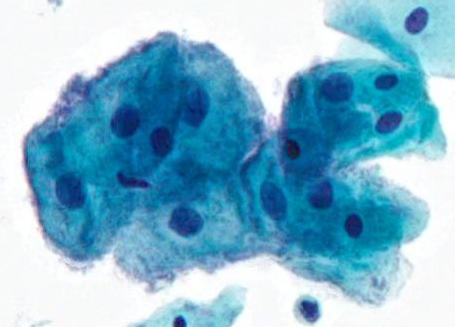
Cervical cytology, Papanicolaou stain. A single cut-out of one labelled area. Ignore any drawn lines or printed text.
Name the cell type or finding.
Seen here: intermediate squamous cell(s) (category: normal cellular component).